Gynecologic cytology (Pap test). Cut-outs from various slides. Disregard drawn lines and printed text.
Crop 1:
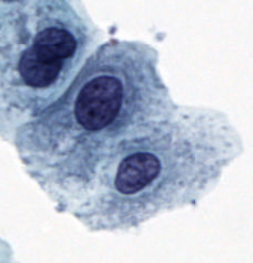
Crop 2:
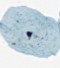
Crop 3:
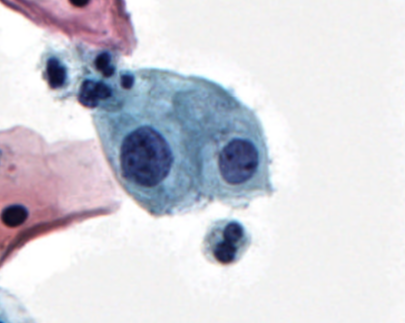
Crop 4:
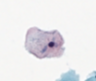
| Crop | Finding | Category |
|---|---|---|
| 1 | ASC-US | epithelial cell abnormality, squamous |
| 2 | superficial squamous cell(s) | normal cellular component |
| 3 | parabasal cell(s) | normal cellular component |
| 4 | superficial squamous cell(s) | normal cellular component |